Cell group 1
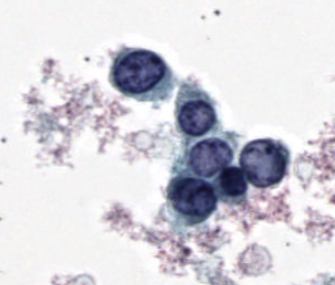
Cervical cytology, Papanicolaou stain.
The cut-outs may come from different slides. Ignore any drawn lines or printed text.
Seen here: adenocarcinoma, not otherwise specified (category: epithelial cell abnormality, glandular).
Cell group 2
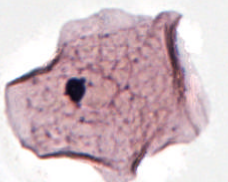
The finding here is superficial squamous cell(s).
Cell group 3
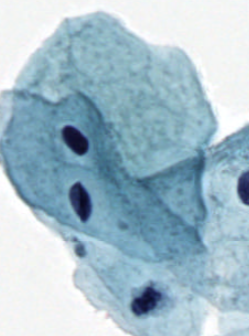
Interpretation: intermediate squamous cell(s).